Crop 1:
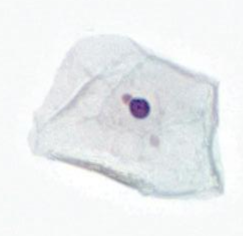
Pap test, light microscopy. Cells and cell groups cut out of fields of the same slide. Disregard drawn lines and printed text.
Superficial squamous cell(s).
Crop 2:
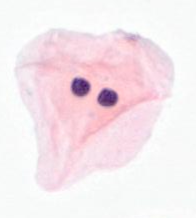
The finding here is superficial squamous cell(s).
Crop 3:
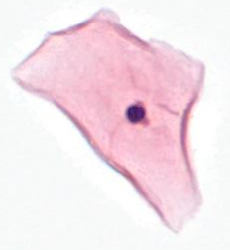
Interpretation: superficial squamous cell(s).
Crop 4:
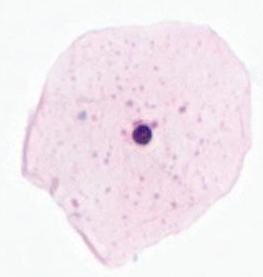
The finding here is superficial squamous cell(s).
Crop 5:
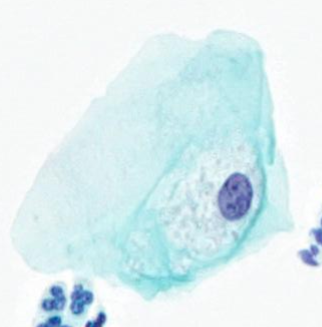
Seen here: atypical squamous cells of undetermined significance (ASC-US) (category: epithelial cell abnormality, squamous).
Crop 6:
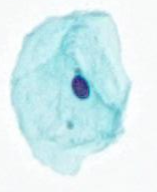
Interpretation: superficial squamous cell(s).
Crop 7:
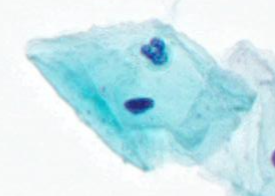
Seen here: superficial squamous cell(s) (category: normal cellular component).
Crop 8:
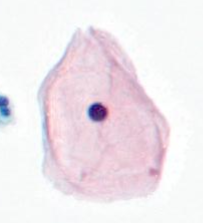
The finding here is superficial squamous cell(s).